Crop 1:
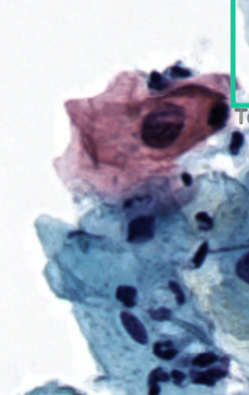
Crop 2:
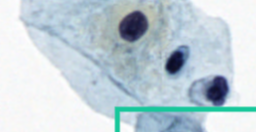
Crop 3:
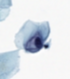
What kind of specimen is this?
Pap test, light microscopy.
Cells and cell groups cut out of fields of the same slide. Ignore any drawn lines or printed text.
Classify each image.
Crop 1: ASC-US
Crop 2: intermediate squamous cell(s)
Crop 3: low-grade squamous intraepithelial lesion (LSIL)